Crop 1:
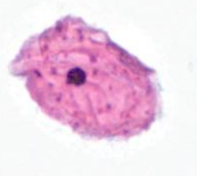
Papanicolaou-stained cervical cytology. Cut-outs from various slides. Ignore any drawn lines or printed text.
Interpretation: superficial squamous cell(s).
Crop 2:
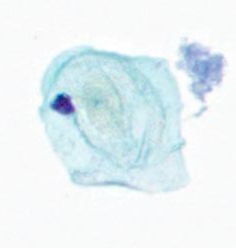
Seen here: superficial squamous cell(s) (category: normal cellular component).
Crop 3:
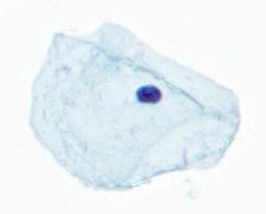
Superficial squamous cell(s). Category: normal cellular component.
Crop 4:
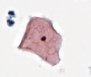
This shows superficial squamous cell(s).
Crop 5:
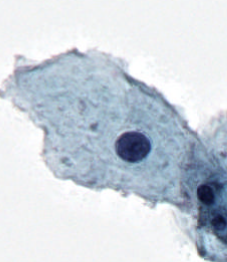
This shows intermediate squamous cell(s).